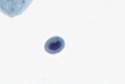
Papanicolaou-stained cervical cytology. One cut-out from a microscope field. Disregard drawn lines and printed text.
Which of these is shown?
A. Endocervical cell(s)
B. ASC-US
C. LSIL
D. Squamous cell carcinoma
C. LSIL